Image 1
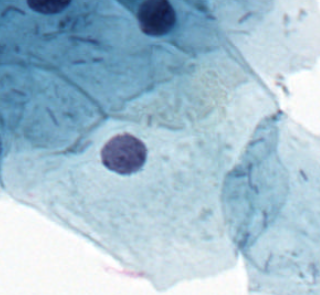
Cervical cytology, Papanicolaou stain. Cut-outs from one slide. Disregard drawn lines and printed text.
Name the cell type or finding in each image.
Intermediate squamous cell(s). Category: normal cellular component.
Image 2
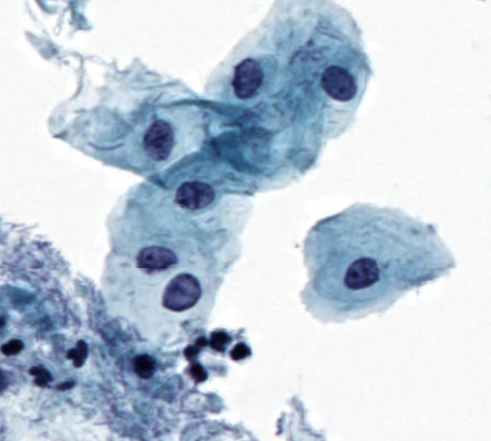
Intermediate squamous cell(s). Category: normal cellular component.
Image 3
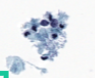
Neutrophil(s).
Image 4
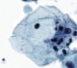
Intermediate squamous cell(s).
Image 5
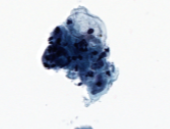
Interpretation: neutrophil(s).
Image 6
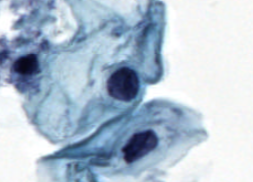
Seen here: intermediate squamous cell(s) (category: normal cellular component).